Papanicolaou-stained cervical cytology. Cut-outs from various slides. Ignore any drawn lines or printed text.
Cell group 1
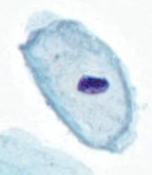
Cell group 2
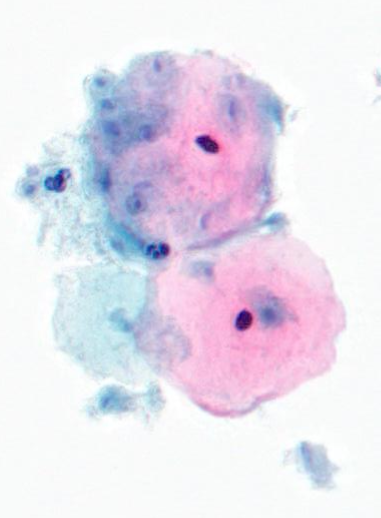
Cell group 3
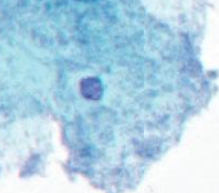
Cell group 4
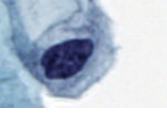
Cell group 1: ASC-US
Cell group 2: Trichomonas vaginalis
Cell group 3: Gardnerella vaginalis
Cell group 4: LSIL